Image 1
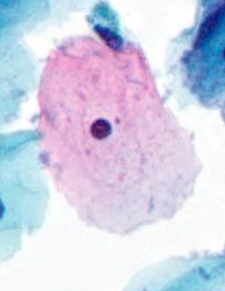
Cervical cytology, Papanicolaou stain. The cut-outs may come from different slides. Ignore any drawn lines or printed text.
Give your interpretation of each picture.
Interpretation: superficial squamous cell(s).
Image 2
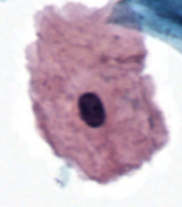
Read as superficial squamous cell(s).
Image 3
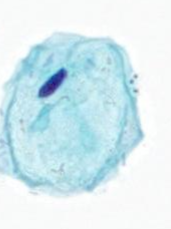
This shows superficial squamous cell(s).
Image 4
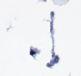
This shows polymorphonuclear neutrophil(s).